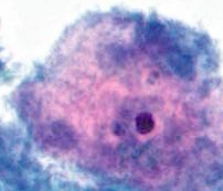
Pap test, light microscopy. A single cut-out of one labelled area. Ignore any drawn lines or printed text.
{"finding": "Gardnerella vaginalis", "category": "organism"}